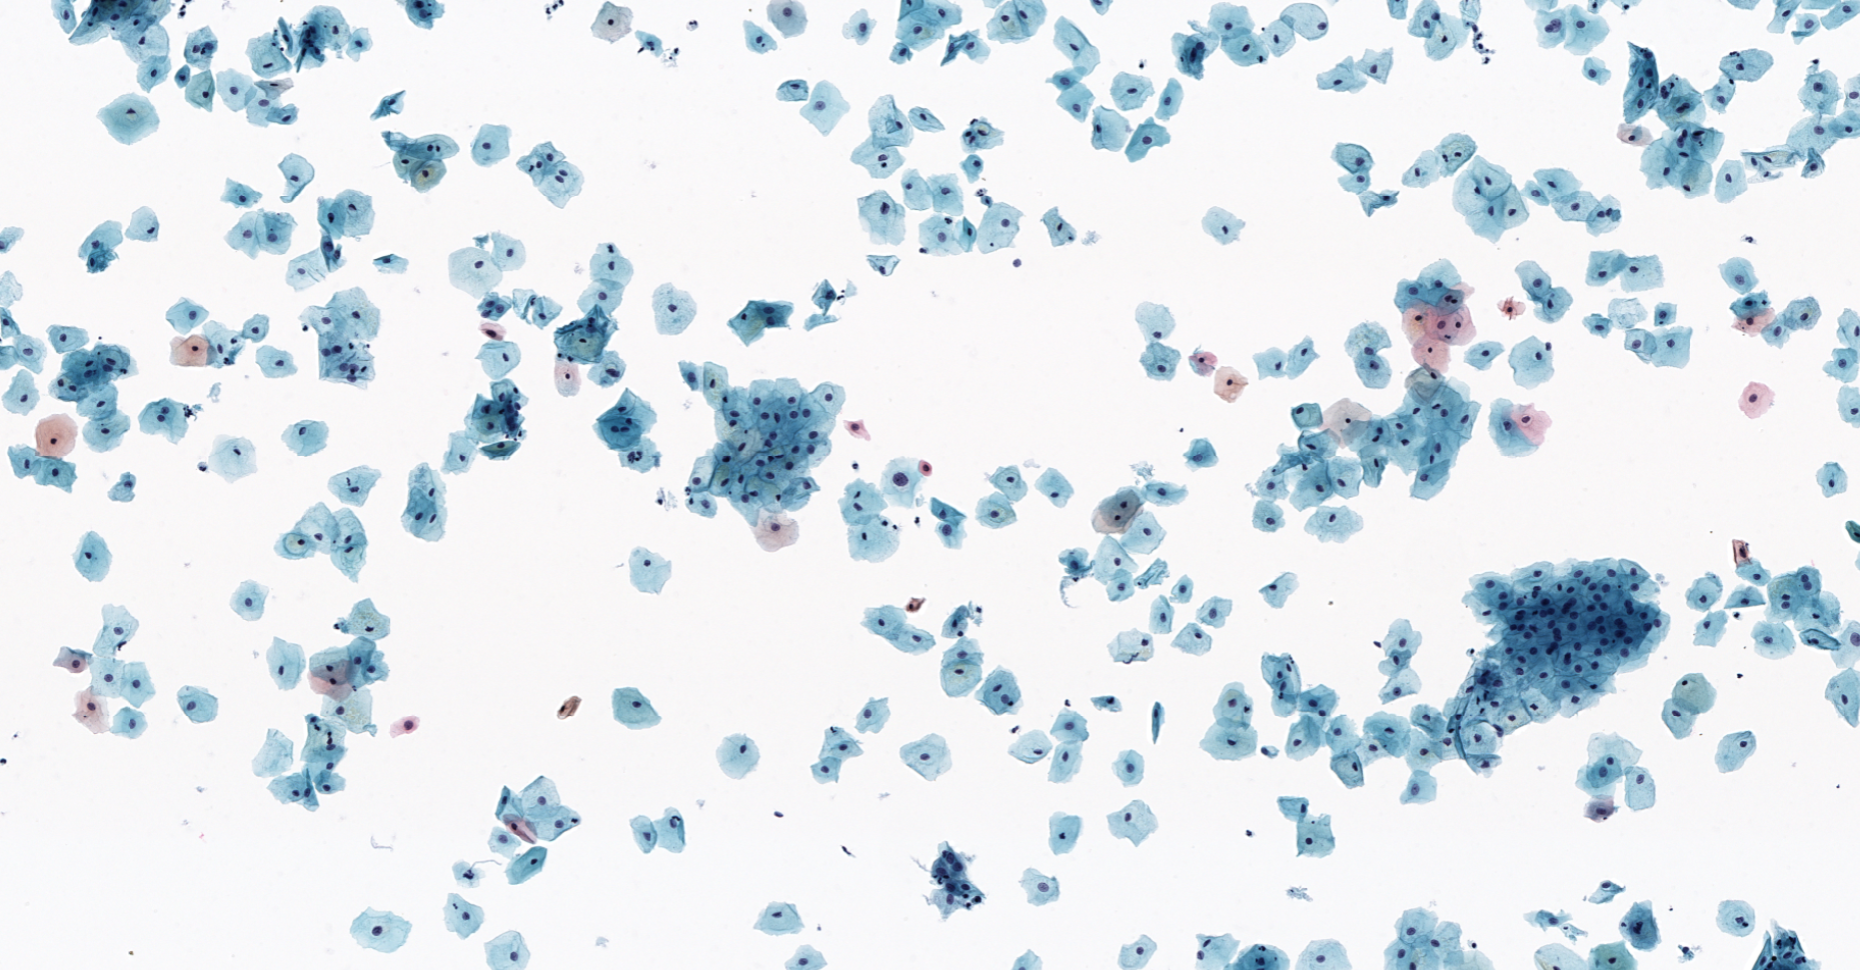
Cervical Pap test under the microscope.
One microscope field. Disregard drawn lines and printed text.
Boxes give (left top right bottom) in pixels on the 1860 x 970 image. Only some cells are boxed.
- (868 451 932 508): atypical squamous cells of undetermined significance (ASC-US)
- (927 516 967 551): atypical squamous cells of undetermined significance (ASC-US)